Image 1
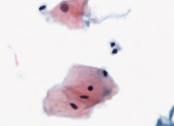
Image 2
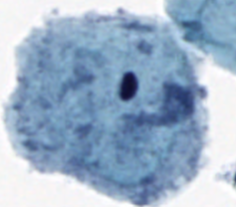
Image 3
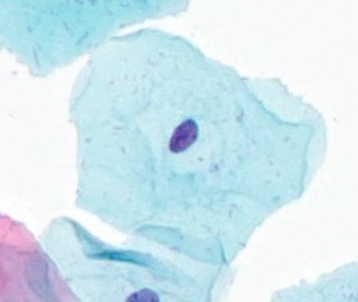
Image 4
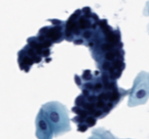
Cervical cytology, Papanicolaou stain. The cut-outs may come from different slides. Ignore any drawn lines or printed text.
Image 1: keratotic change
Image 2: shift in flora suggestive of bacterial vaginosis
Image 3: intermediate squamous cell(s)
Image 4: endocervical cell(s)